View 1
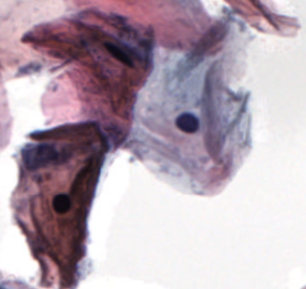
Cervical cytology, Papanicolaou stain.
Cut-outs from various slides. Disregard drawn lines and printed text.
The finding here is superficial squamous cell(s).
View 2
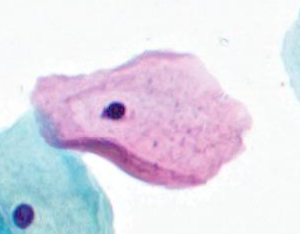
The finding here is superficial squamous cell(s).